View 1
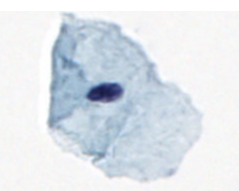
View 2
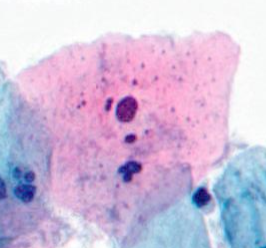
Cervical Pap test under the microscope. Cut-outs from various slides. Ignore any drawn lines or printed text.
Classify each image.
View 1: intermediate squamous cell(s)
View 2: superficial squamous cell(s)